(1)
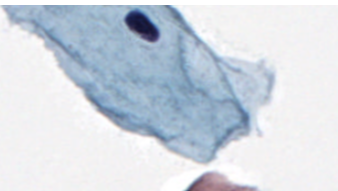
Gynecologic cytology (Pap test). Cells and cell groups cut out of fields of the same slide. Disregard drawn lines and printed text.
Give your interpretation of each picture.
Read as superficial squamous cell(s).
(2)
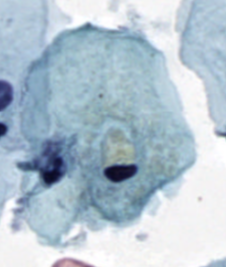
Superficial squamous cell(s).
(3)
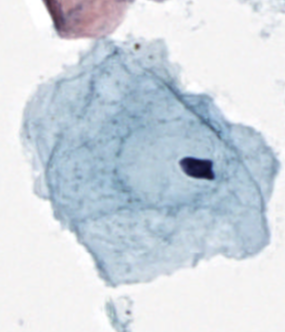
Seen here: superficial squamous cell(s) (category: normal cellular component).
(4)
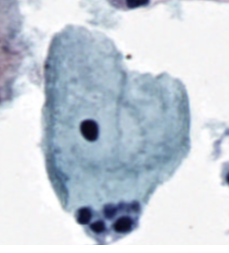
Read as superficial squamous cell(s).
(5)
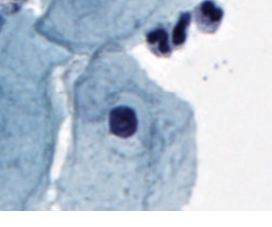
Intermediate squamous cell(s).
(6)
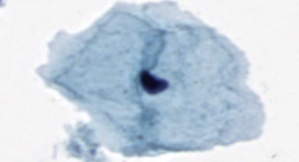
Seen here: superficial squamous cell(s) (category: normal cellular component).
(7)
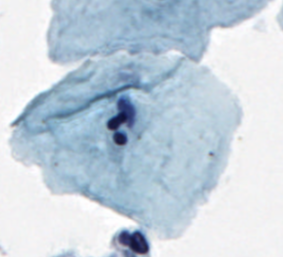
Read as superficial squamous cell(s).
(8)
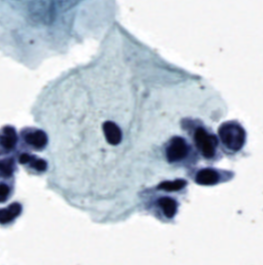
Interpretation: superficial squamous cell(s).